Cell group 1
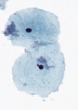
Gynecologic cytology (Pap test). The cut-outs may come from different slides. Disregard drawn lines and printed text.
{"finding": "superficial squamous cell(s)", "category": "normal cellular component"}
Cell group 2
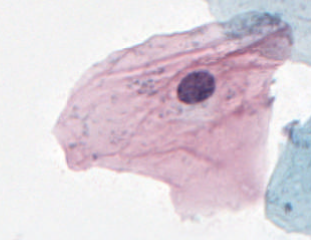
{"finding": "superficial squamous cell(s)", "category": "normal cellular component"}
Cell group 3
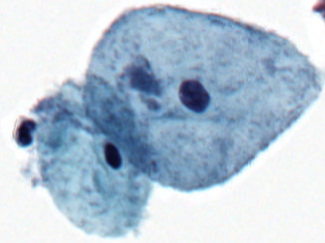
{"finding": "intermediate squamous cell(s)", "category": "normal cellular component"}
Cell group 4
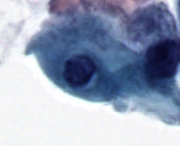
{"finding": "intermediate squamous cell(s)", "category": "normal cellular component"}
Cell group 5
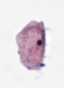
{"finding": "superficial squamous cell(s)", "category": "normal cellular component"}
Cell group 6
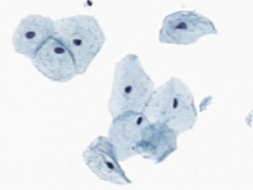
{"finding": "intermediate squamous cell(s)", "category": "normal cellular component"}